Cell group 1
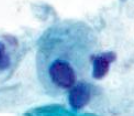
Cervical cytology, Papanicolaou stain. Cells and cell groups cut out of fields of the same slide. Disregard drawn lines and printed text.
This shows squamous metaplasia.
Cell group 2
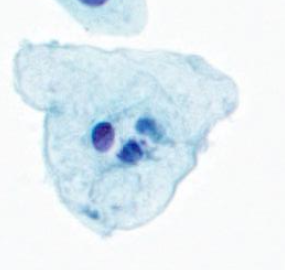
Interpretation: intermediate squamous cell(s).
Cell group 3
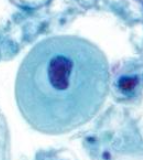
This shows squamous metaplasia.